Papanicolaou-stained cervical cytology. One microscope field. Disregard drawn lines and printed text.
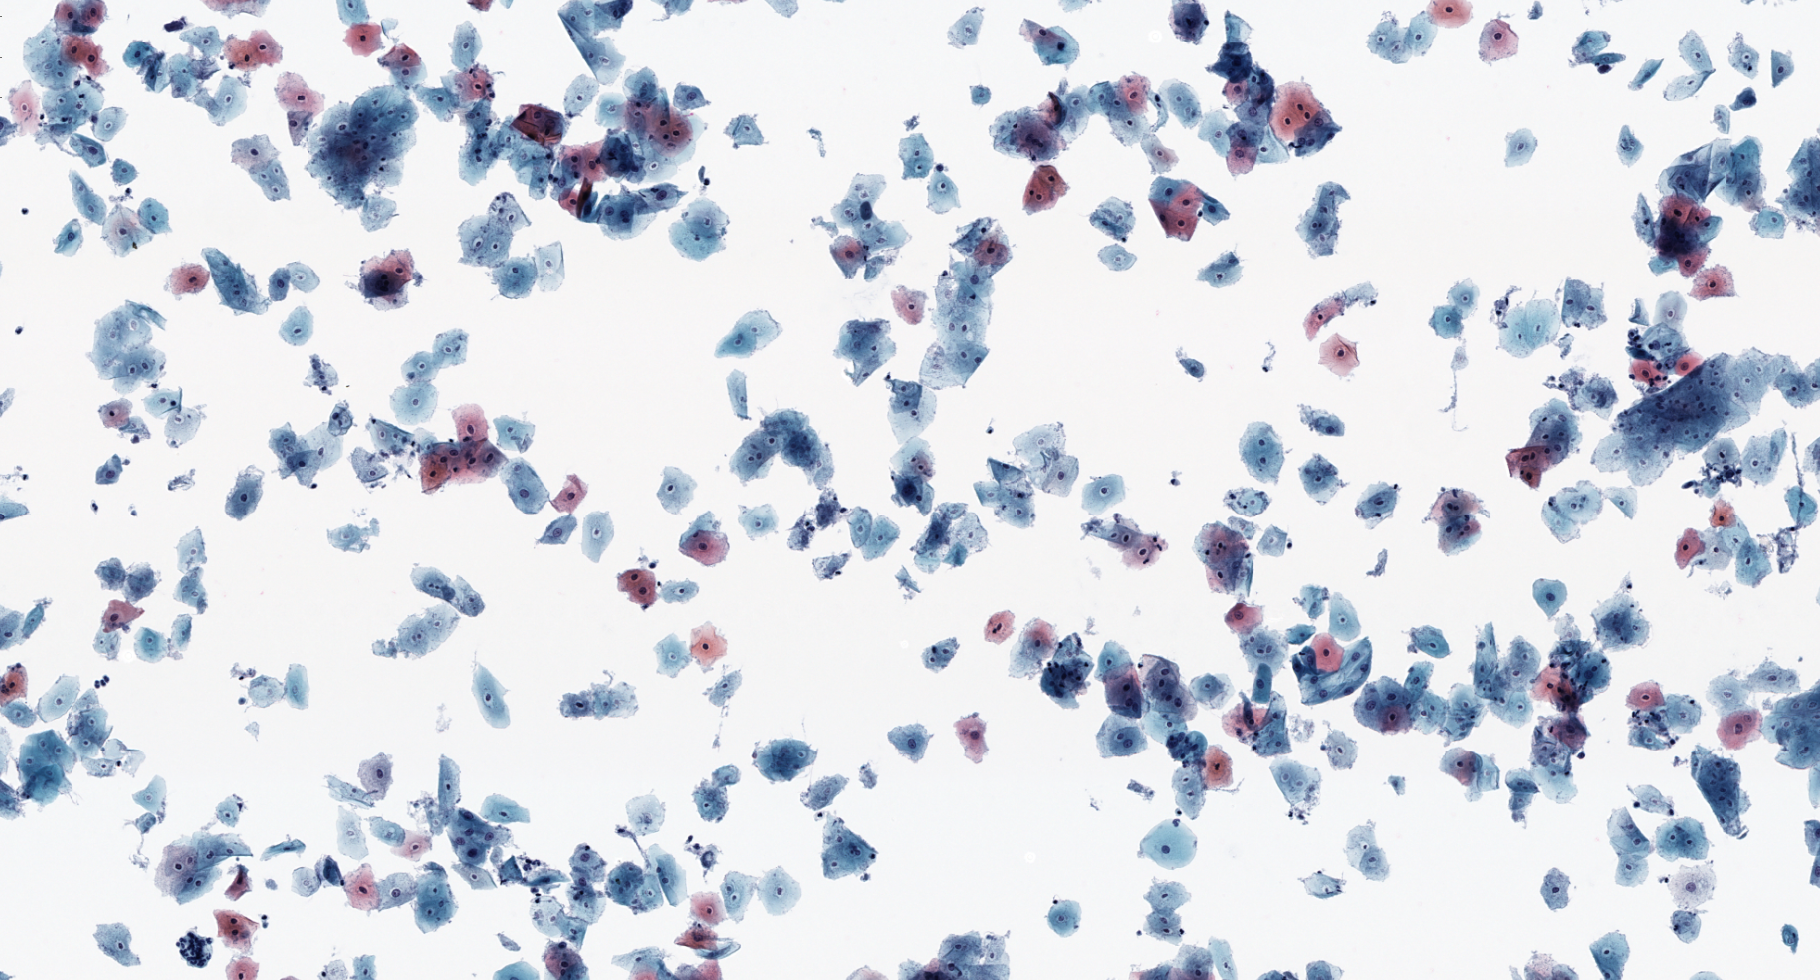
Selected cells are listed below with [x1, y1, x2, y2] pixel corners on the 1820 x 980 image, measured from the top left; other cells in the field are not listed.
- [422, 637, 558, 751]: squamous cell(s) with a perinuclear halo
- [606, 437, 740, 544]: squamous cell(s) with a perinuclear halo
- [690, 287, 798, 384]: squamous cell(s) with a perinuclear halo
- [1062, 456, 1149, 527]: squamous cell(s) with a perinuclear halo